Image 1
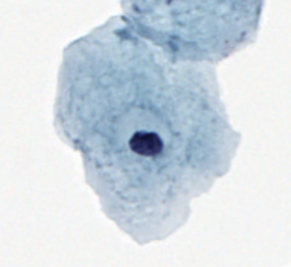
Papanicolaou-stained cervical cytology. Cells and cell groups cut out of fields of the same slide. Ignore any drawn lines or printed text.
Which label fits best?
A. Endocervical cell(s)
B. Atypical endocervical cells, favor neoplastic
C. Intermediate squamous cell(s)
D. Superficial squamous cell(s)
C. Intermediate squamous cell(s)
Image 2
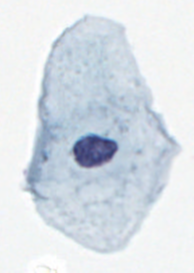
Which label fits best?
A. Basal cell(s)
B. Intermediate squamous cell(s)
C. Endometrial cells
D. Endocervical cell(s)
B. Intermediate squamous cell(s)